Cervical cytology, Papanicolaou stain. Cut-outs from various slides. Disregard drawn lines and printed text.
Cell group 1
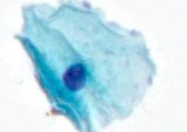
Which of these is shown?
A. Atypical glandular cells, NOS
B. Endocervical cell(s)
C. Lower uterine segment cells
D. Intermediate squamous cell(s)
D. Intermediate squamous cell(s)
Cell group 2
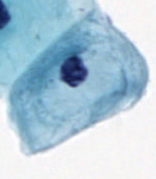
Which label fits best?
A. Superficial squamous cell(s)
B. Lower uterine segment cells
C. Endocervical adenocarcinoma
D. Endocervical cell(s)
A. Superficial squamous cell(s)
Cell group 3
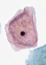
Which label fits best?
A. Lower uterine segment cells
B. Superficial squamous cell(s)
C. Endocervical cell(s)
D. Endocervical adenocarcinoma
B. Superficial squamous cell(s)